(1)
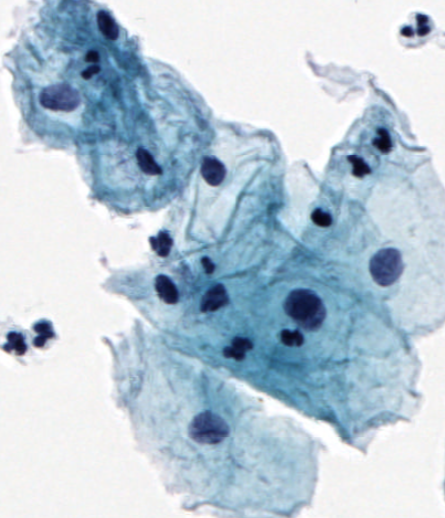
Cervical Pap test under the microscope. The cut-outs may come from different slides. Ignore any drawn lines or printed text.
Intermediate squamous cell(s). Category: normal cellular component.
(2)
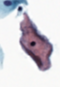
Superficial squamous cell(s). Category: normal cellular component.
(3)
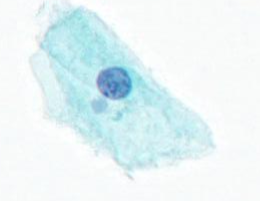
This shows intermediate squamous cell(s).
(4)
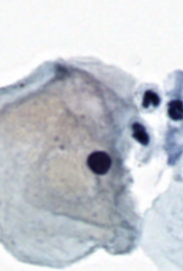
Seen here: superficial squamous cell(s) (category: normal cellular component).
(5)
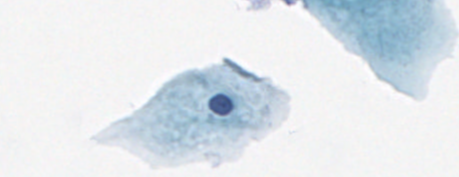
This shows superficial squamous cell(s).
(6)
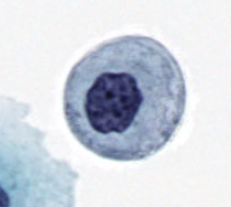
This shows atypical squamous cells, cannot exclude HSIL (ASC-H).
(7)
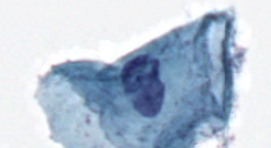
Interpretation: ASC-US.
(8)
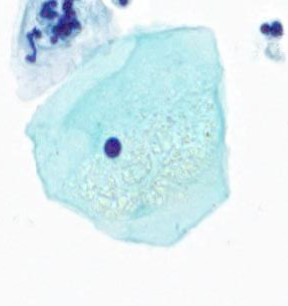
Interpretation: superficial squamous cell(s).